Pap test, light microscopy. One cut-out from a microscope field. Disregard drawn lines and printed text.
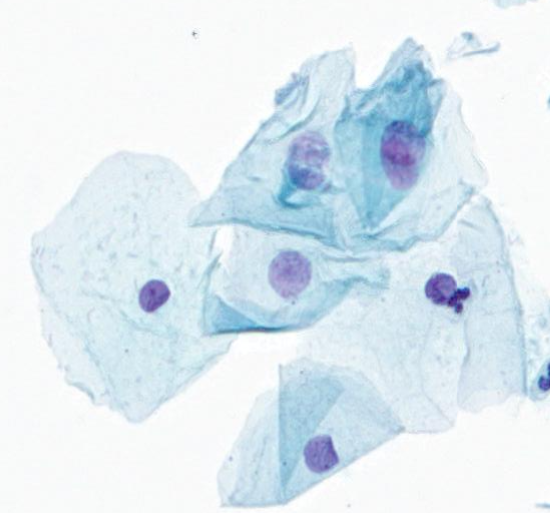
Finding: intermediate squamous cell(s)
Category: normal cellular component